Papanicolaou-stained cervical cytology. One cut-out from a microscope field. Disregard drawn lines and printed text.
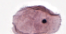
Superficial squamous cell(s). Category: normal cellular component.